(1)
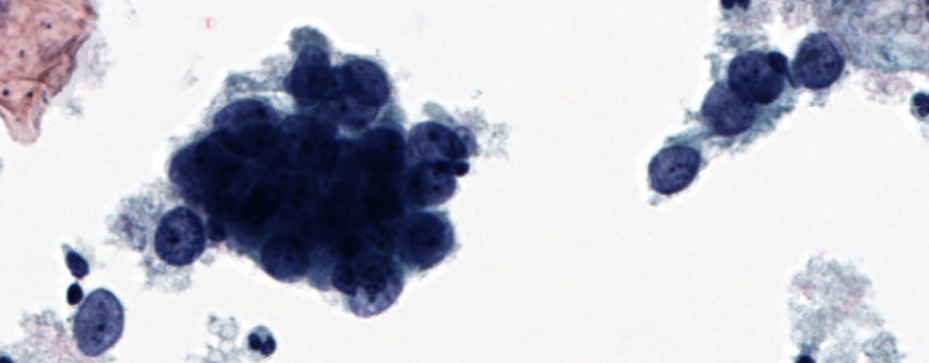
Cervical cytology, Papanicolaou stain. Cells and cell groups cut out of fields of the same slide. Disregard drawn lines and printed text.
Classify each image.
The finding here is endometrial cells.
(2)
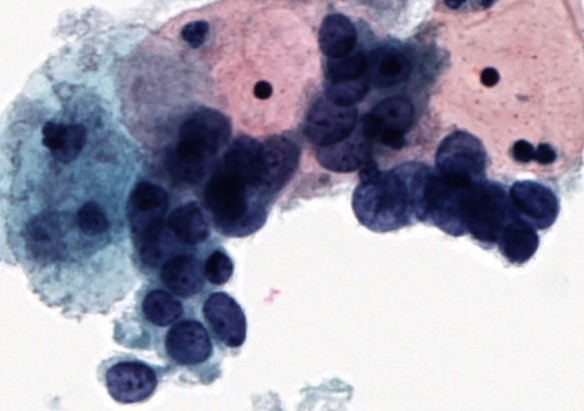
The finding here is endometrial cells.
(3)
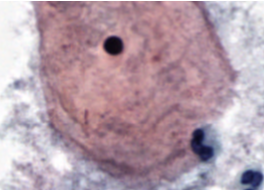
The finding here is superficial squamous cell(s).
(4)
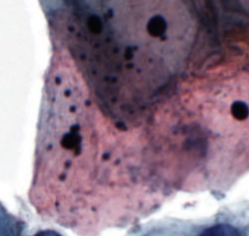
This shows superficial squamous cell(s).
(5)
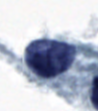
The finding here is HSIL.
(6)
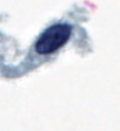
Seen here: squamous metaplasia (category: non-neoplastic finding).
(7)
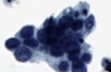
HSIL. Category: epithelial cell abnormality, squamous.
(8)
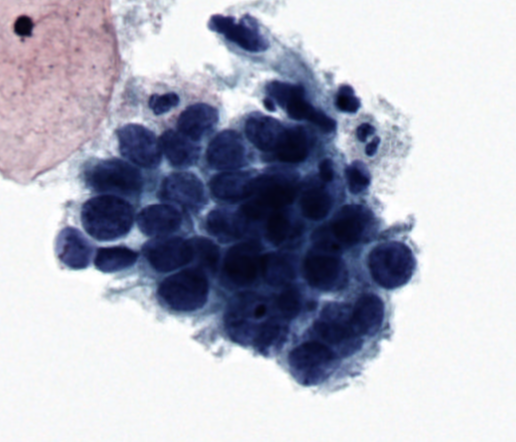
The finding here is endometrial cells.